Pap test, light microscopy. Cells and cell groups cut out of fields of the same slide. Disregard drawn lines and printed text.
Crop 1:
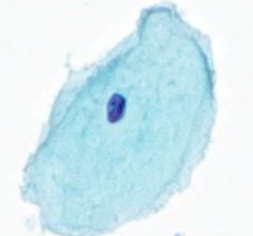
This shows superficial squamous cell(s).
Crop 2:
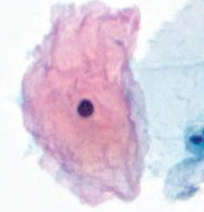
The finding here is superficial squamous cell(s).
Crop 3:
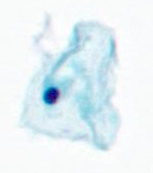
Interpretation: superficial squamous cell(s).
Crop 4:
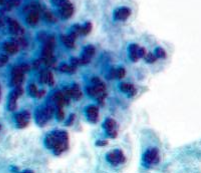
Polymorphonuclear neutrophil(s).
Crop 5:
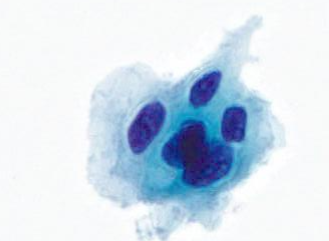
Seen here: ASC-H (category: epithelial cell abnormality, squamous).